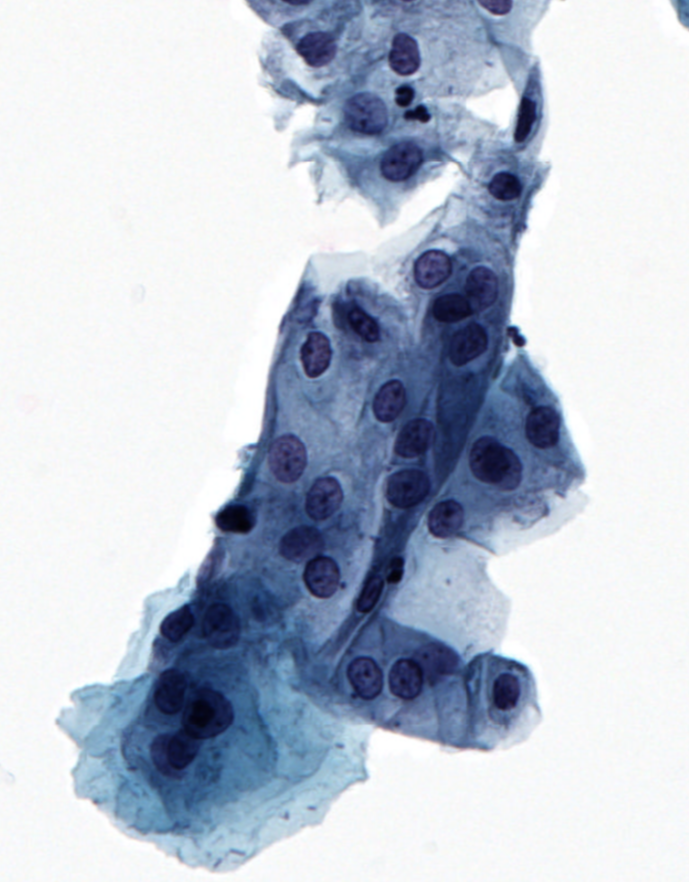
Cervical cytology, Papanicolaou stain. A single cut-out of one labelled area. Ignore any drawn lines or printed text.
Intermediate squamous cell(s). Category: normal cellular component.